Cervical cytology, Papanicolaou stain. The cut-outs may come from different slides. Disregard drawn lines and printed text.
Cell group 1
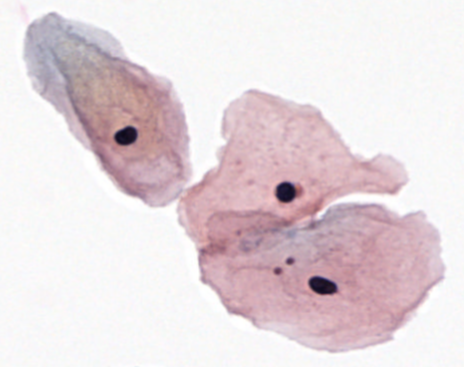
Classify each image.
Interpretation: superficial squamous cell(s).
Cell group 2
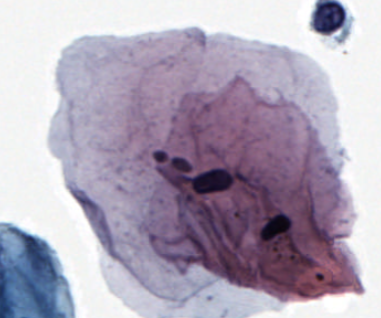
Superficial squamous cell(s). Category: normal cellular component.
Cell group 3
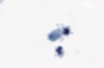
Interpretation: Trichomonas vaginalis.
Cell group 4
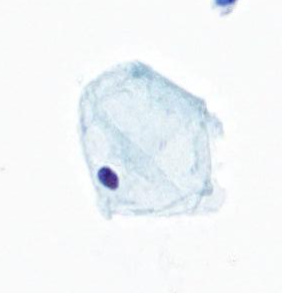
Superficial squamous cell(s). Category: normal cellular component.
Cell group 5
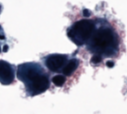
This shows cell(s) infected with herpes simplex virus (HSV).